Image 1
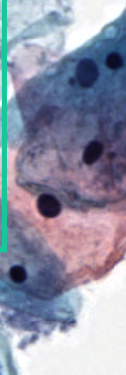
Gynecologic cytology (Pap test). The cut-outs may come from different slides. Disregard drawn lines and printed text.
The finding here is superficial squamous cell(s).
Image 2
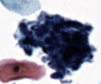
This shows endocervical cell(s).
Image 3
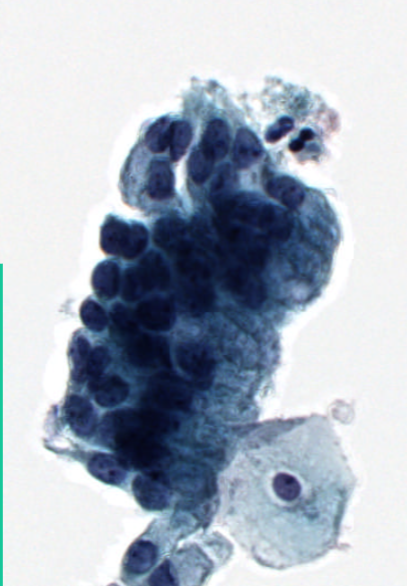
Endocervical cell(s). Category: normal cellular component.
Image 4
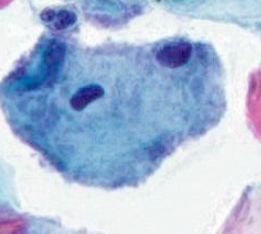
Gardnerella vaginalis (shift in flora suggestive of bacterial vaginosis). Category: organism.